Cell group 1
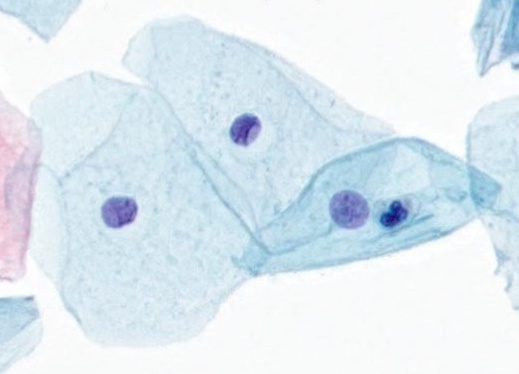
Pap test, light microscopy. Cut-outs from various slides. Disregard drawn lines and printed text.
Interpretation: intermediate squamous cell(s).
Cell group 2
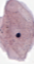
Seen here: superficial squamous cell(s) (category: normal cellular component).